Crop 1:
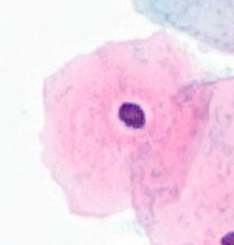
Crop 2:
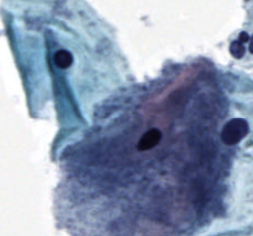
Pap test, light microscopy.
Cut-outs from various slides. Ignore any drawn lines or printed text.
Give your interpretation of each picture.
Crop 1: superficial squamous cell(s)
Crop 2: Gardnerella vaginalis